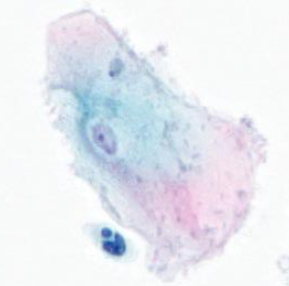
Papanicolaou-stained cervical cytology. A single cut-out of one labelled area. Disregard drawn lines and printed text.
Seen here: superficial squamous cell(s) (category: normal cellular component).